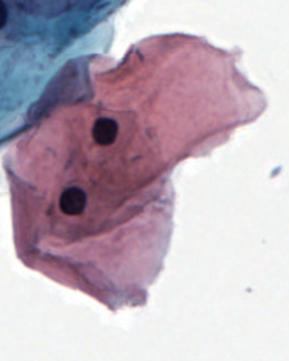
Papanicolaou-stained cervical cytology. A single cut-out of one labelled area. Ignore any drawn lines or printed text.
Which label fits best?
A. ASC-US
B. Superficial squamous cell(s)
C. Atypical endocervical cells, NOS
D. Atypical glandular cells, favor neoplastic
B. Superficial squamous cell(s)